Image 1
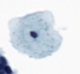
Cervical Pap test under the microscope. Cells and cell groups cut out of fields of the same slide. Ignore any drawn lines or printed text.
The finding here is superficial squamous cell(s).
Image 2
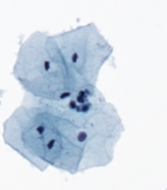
Read as superficial squamous cell(s).
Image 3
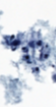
Read as neutrophil(s).
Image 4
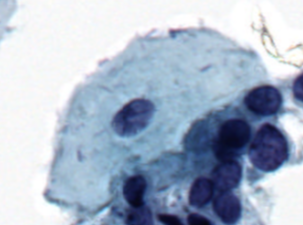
Interpretation: intermediate squamous cell(s).
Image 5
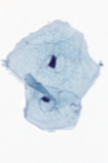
The finding here is superficial squamous cell(s).
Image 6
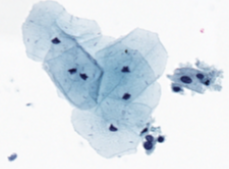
Read as superficial squamous cell(s).
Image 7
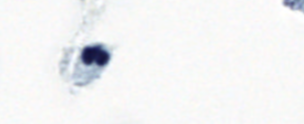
Read as neutrophil(s).
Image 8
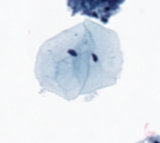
This shows superficial squamous cell(s).